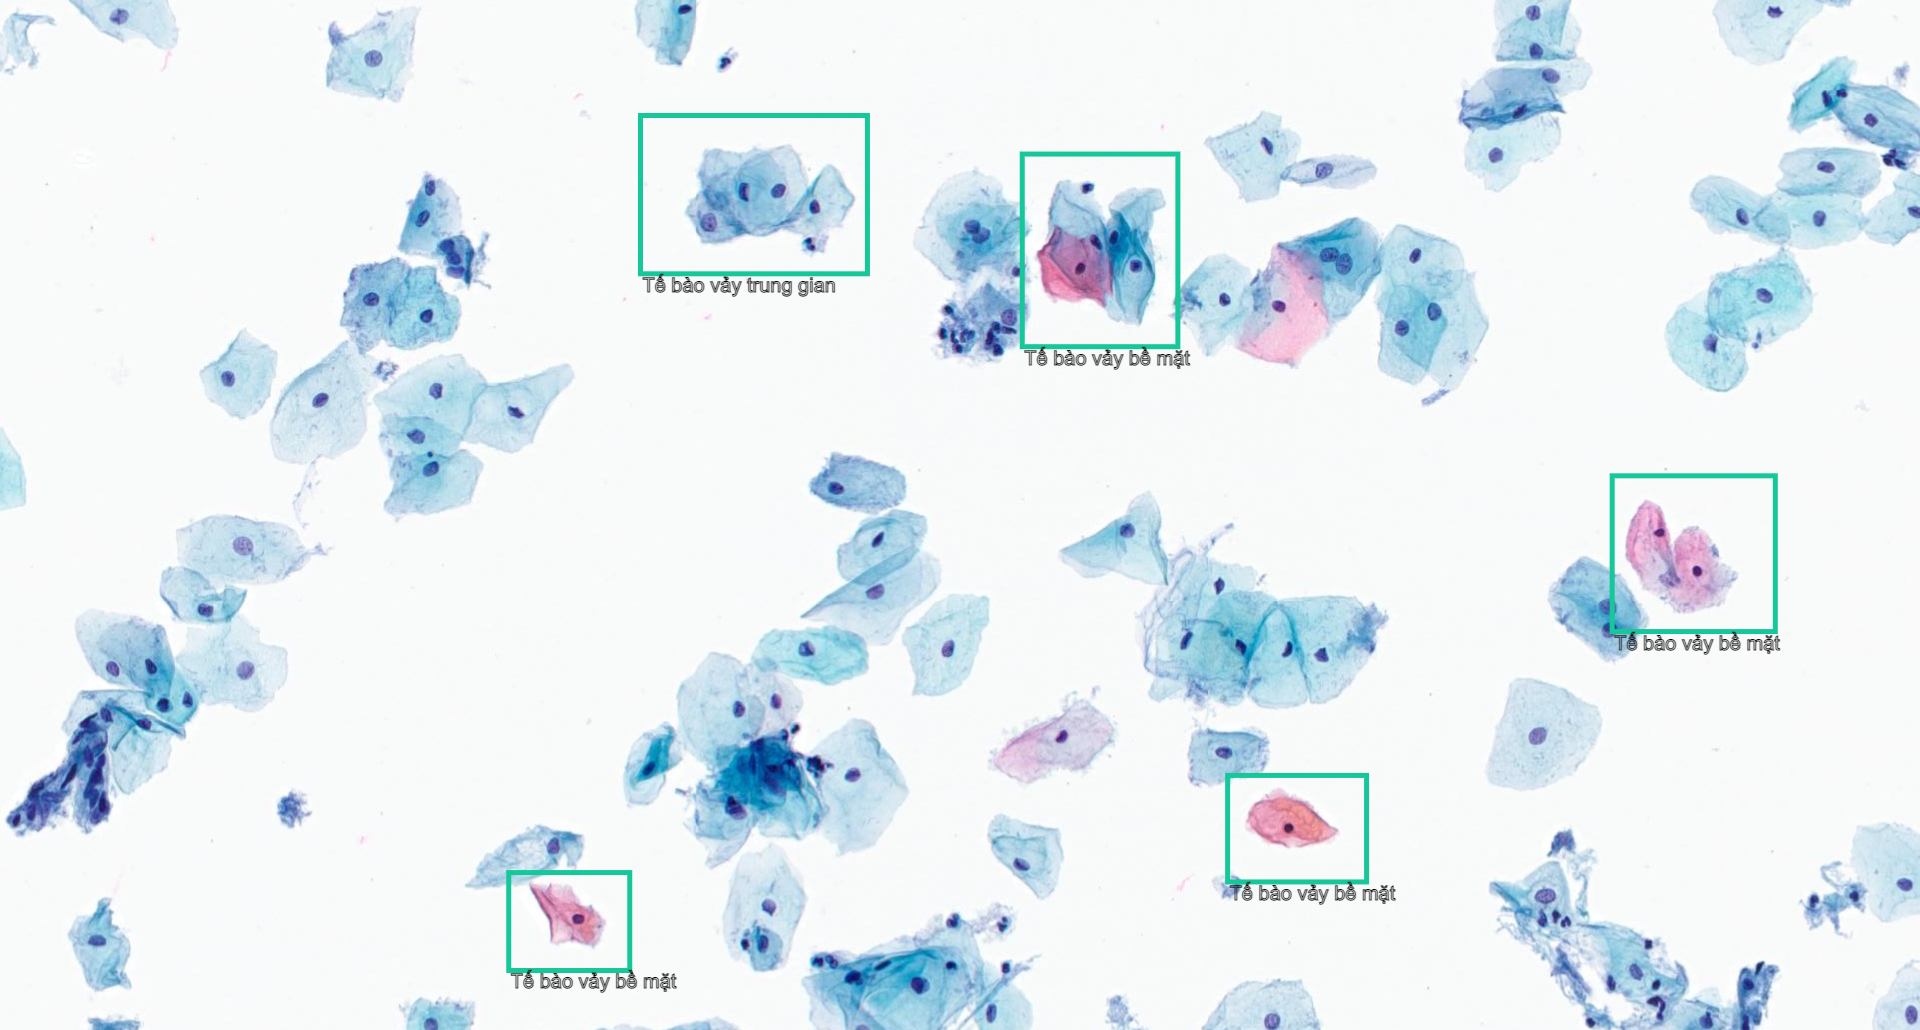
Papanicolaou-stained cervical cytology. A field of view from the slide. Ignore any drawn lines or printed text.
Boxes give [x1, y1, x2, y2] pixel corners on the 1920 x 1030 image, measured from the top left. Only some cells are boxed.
Intermediate squamous cell(s) at [158, 493, 346, 715]
Endocervical glandular cell(s) at [423, 212, 501, 306]
Superficial squamous cell(s) at [509, 873, 630, 970]
Intermediate squamous cell(s) at [640, 115, 867, 274]
Superficial squamous cell(s) at [1022, 154, 1178, 347]
Superficial squamous cell(s) at [1228, 775, 1367, 882]
Superficial squamous cell(s) at [1612, 476, 1775, 632]